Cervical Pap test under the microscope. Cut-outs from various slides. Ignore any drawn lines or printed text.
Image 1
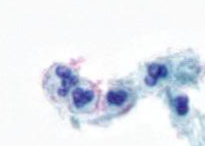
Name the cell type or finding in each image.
Read as polymorphonuclear neutrophil(s).
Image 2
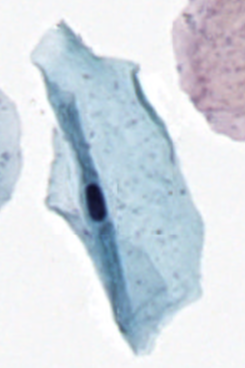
Interpretation: superficial squamous cell(s).
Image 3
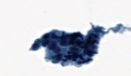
Interpretation: endocervical cell(s).
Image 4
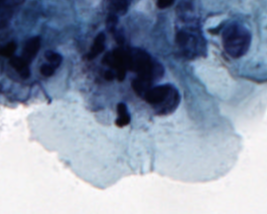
The finding here is intermediate squamous cell(s).